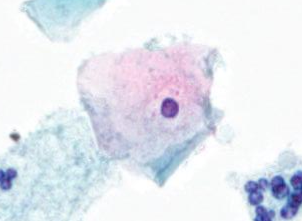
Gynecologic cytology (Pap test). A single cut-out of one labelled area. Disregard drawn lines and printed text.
Finding: superficial squamous cell(s)
Category: normal cellular component